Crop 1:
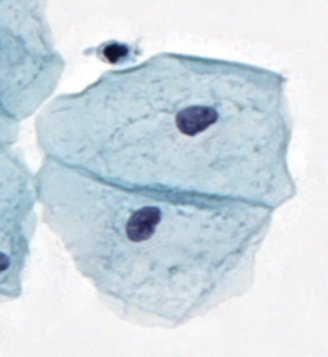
Pap test, light microscopy.
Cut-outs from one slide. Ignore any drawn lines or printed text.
Finding: intermediate squamous cell(s)
Category: normal cellular component
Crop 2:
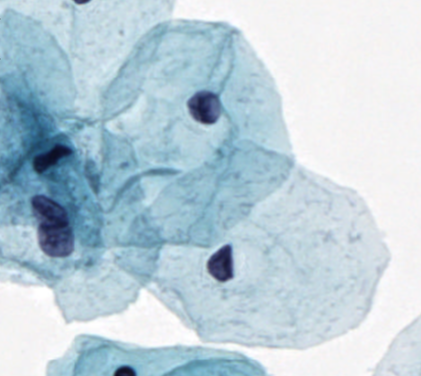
Finding: intermediate squamous cell(s)
Category: normal cellular component
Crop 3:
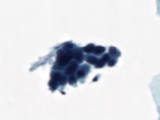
Finding: endocervical glandular cell(s)
Category: normal cellular component
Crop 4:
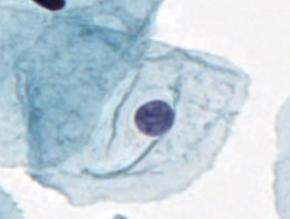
Finding: intermediate squamous cell(s)
Category: normal cellular component
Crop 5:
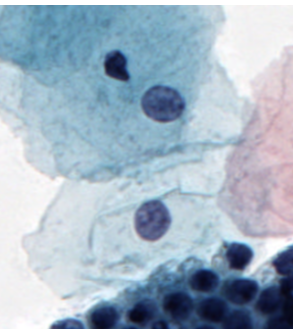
Finding: intermediate squamous cell(s)
Category: normal cellular component
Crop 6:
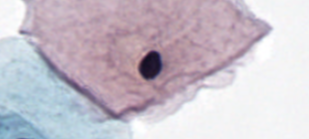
Finding: superficial squamous cell(s)
Category: normal cellular component